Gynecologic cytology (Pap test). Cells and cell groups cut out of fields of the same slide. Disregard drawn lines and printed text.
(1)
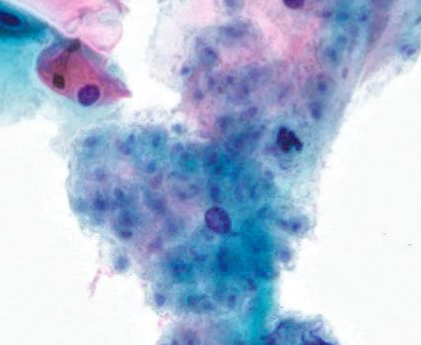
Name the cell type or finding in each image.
Trichomonas vaginalis.
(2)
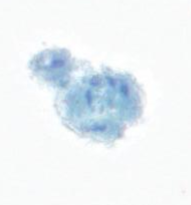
The finding here is Trichomonas vaginalis.
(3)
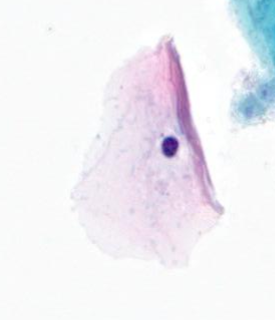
Seen here: superficial squamous cell(s) (category: normal cellular component).
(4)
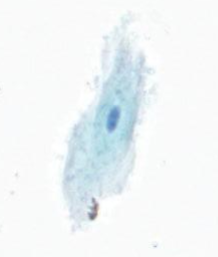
Superficial squamous cell(s). Category: normal cellular component.
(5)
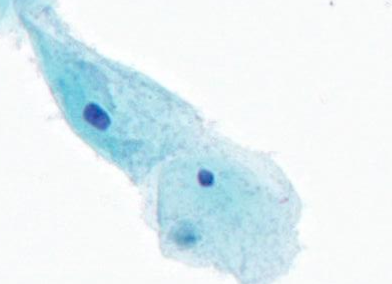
Trichomonas vaginalis.
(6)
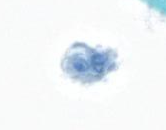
Seen here: Trichomonas vaginalis (category: organism).
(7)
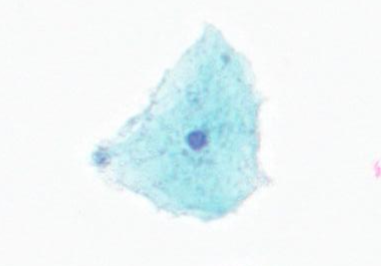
This shows Gardnerella vaginalis.
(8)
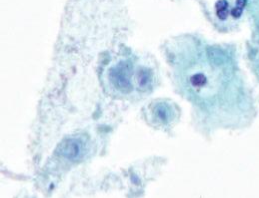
Trichomonas vaginalis. Category: organism.